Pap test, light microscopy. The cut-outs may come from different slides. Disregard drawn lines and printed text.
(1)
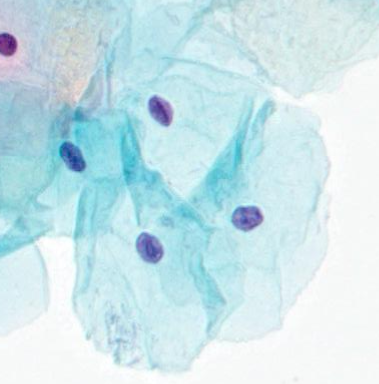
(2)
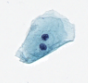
{"image_1": "intermediate squamous cell(s)", "image_2": "intermediate squamous cell(s)"}